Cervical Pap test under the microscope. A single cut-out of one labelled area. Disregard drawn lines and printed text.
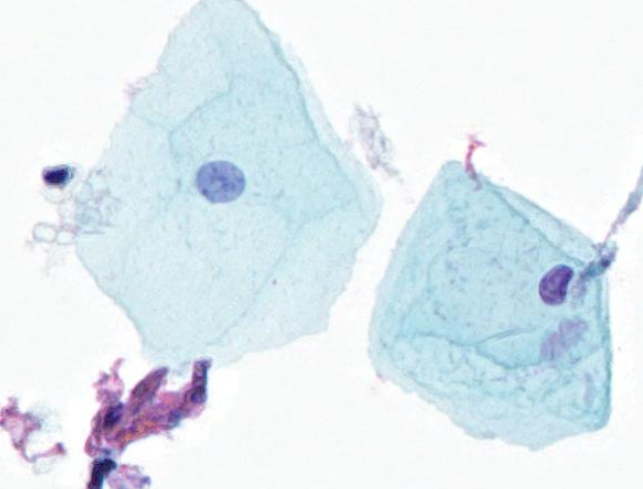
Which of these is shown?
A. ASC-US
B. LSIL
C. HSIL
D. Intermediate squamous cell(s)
D. Intermediate squamous cell(s)